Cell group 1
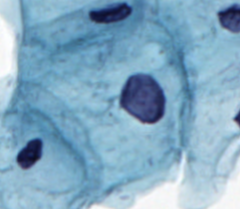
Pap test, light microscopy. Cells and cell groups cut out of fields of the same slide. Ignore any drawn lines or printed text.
Finding: intermediate squamous cell(s)
Category: normal cellular component
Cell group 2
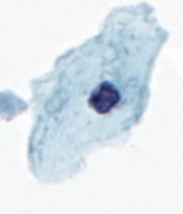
Finding: intermediate squamous cell(s)
Category: normal cellular component
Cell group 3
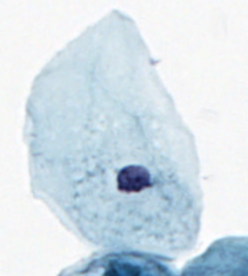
Finding: intermediate squamous cell(s)
Category: normal cellular component
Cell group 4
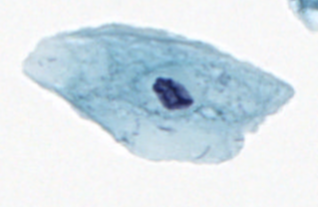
Finding: intermediate squamous cell(s)
Category: normal cellular component
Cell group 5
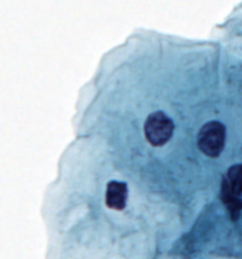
Finding: intermediate squamous cell(s)
Category: normal cellular component